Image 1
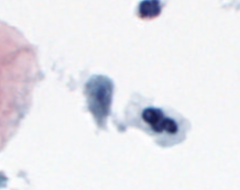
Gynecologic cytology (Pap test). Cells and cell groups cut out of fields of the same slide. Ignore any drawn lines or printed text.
{"finding": "Trichomonas vaginalis", "category": "organism"}
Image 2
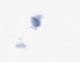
{"finding": "Trichomonas vaginalis", "category": "organism"}
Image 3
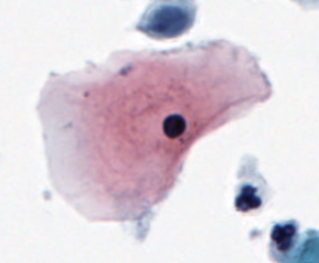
{"finding": "superficial squamous cell(s)", "category": "normal cellular component"}
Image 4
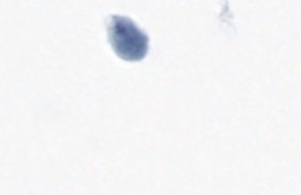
{"finding": "Trichomonas vaginalis", "category": "organism"}
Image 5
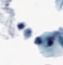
{"finding": "Trichomonas vaginalis", "category": "organism"}
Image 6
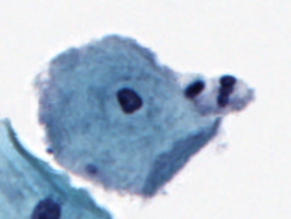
{"finding": "superficial squamous cell(s)", "category": "normal cellular component"}